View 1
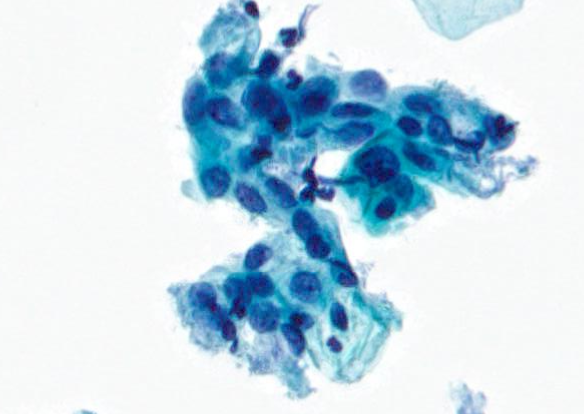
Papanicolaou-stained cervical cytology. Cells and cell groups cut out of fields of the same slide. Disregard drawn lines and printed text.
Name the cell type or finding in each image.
Seen here: squamous metaplasia (category: non-neoplastic finding).
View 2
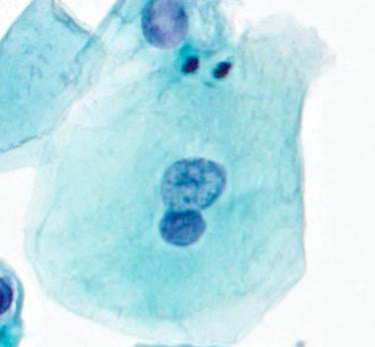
ASC-US.
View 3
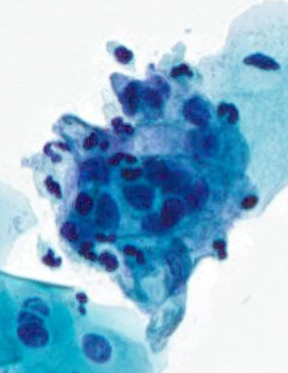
Read as endocervical cell(s).
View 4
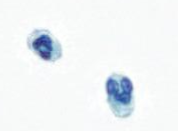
Neutrophil(s).
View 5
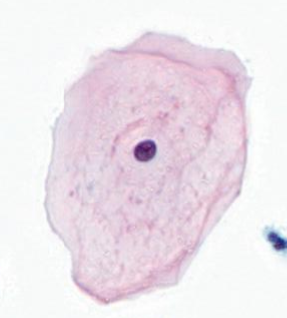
Superficial squamous cell(s). Category: normal cellular component.
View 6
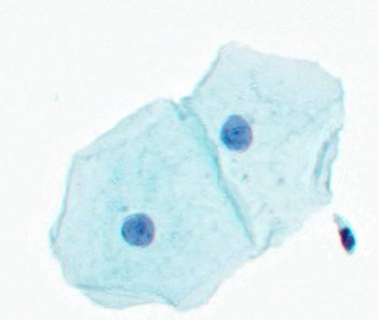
Read as intermediate squamous cell(s).